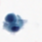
Gynecologic cytology (Pap test).
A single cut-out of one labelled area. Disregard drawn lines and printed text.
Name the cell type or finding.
Squamous metaplasia. Category: non-neoplastic finding.